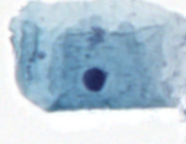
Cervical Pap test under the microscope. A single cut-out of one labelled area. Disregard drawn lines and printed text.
Finding: superficial squamous cell(s)
Category: normal cellular component